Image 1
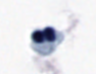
Pap test, light microscopy.
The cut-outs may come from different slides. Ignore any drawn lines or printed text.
This shows neutrophil(s).
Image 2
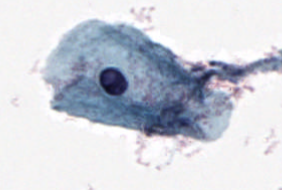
The finding here is intermediate squamous cell(s).